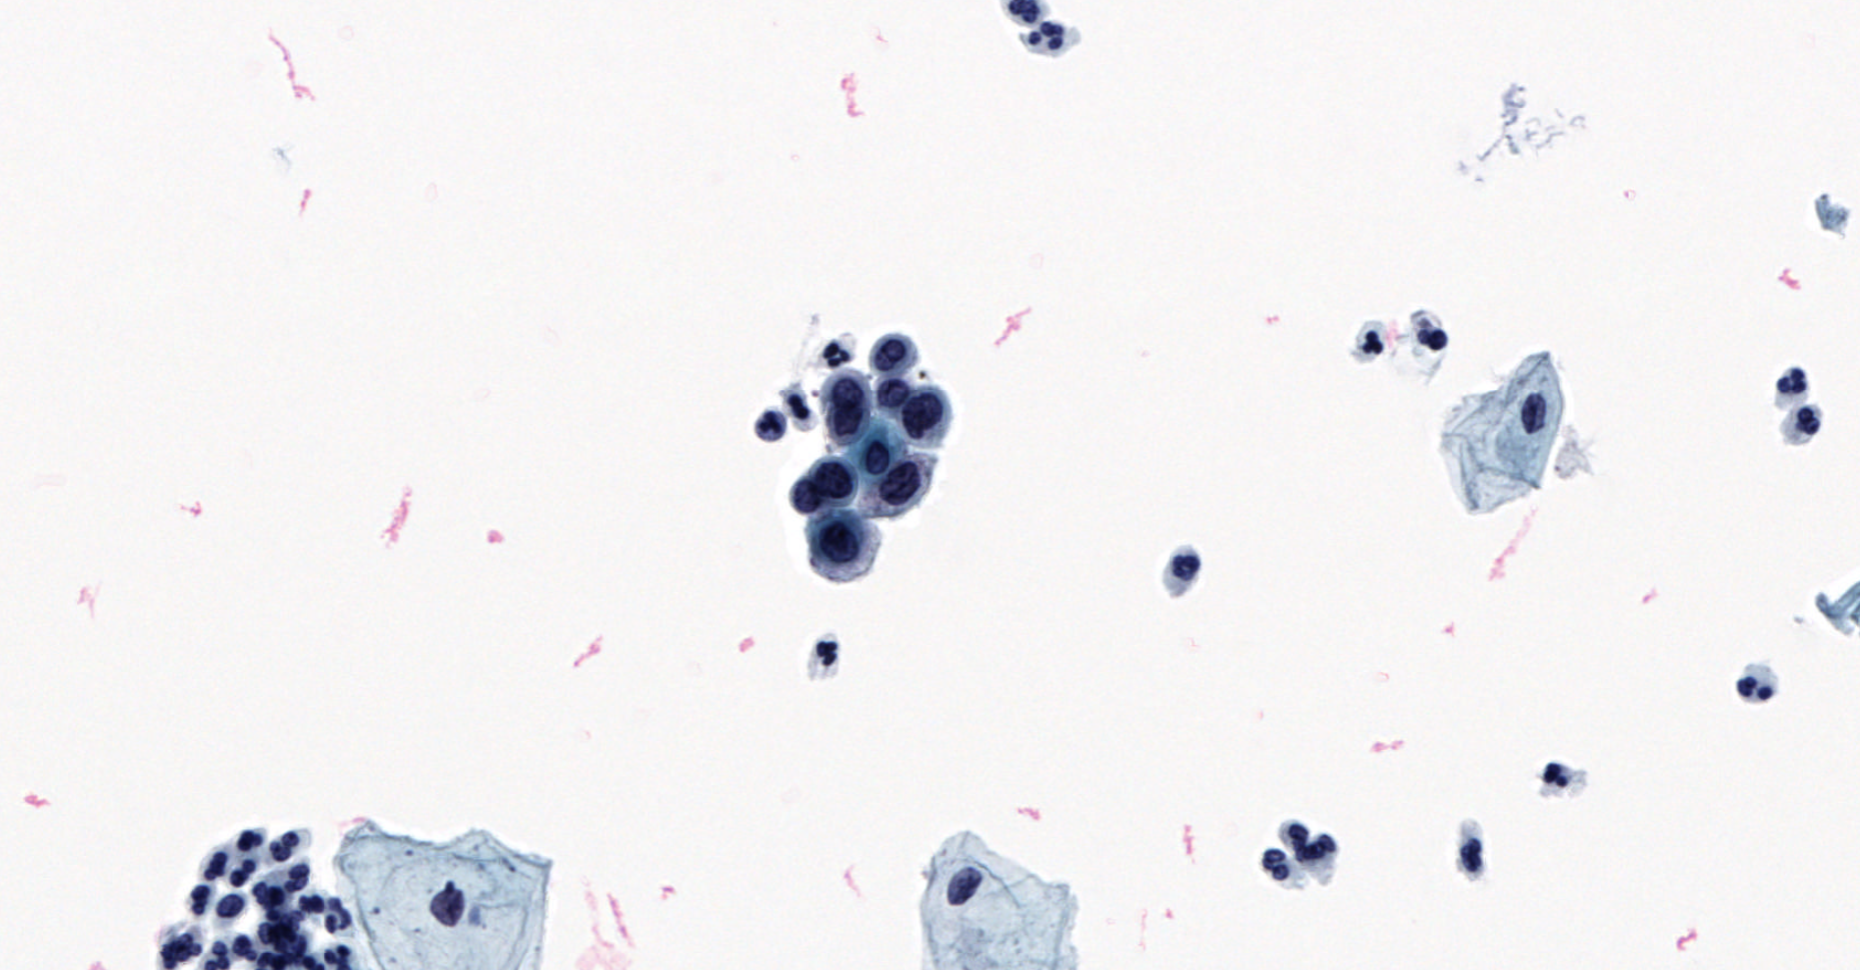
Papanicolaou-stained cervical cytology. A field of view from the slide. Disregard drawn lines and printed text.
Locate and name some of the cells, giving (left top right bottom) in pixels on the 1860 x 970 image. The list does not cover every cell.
1. Intermediate squamous cell(s): (321 810 559 970)
2. High-grade squamous intraepithelial lesion (HSIL): (750 320 966 580)
3. Intermediate squamous cell(s): (916 812 1090 956)
4. Intermediate squamous cell(s): (1421 342 1608 510)